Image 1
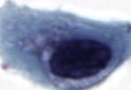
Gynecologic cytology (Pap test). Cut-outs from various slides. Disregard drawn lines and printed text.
Read as atypical squamous cells, cannot exclude HSIL (ASC-H).
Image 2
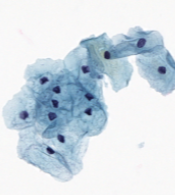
Intermediate squamous cell(s).
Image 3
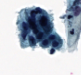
Interpretation: squamous metaplasia.
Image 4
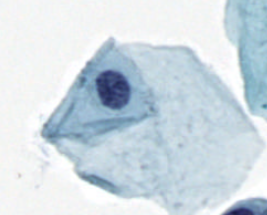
Read as intermediate squamous cell(s).
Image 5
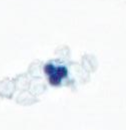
The finding here is neutrophil(s).
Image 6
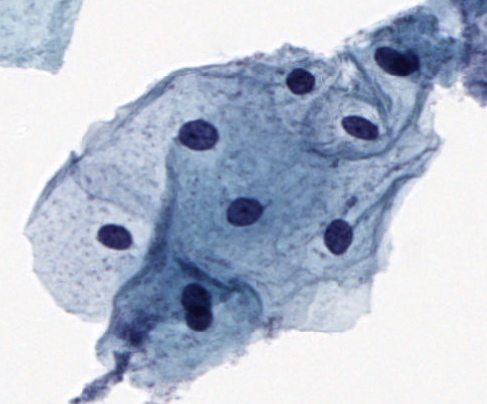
The finding here is intermediate squamous cell(s).
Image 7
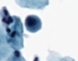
Atypical squamous cells, cannot exclude HSIL (ASC-H).
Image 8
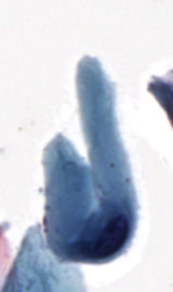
Squamous metaplasia.